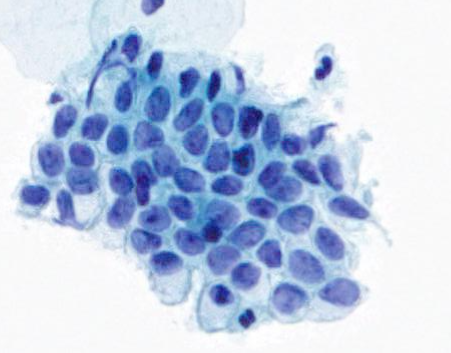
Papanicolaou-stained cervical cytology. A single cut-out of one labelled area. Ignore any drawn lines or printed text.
Read as endocervical glandular cell(s).